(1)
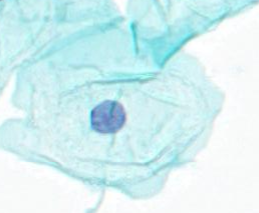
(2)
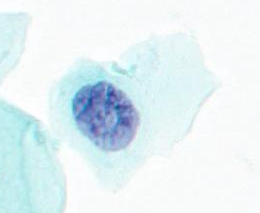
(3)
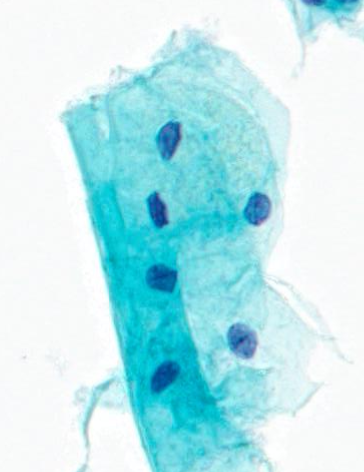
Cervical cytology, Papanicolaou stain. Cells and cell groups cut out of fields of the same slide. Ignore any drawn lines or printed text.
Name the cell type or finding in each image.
Image 1: intermediate squamous cell(s)
Image 2: LSIL
Image 3: intermediate squamous cell(s)